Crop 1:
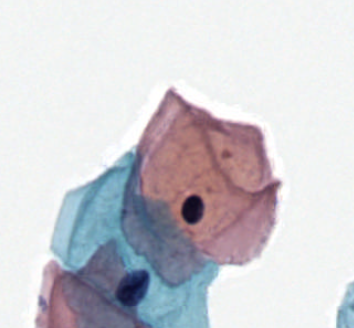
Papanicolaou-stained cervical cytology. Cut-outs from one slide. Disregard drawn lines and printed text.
Seen here: superficial squamous cell(s) (category: normal cellular component).
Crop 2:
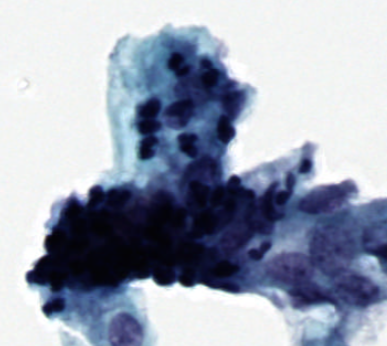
This shows neutrophil(s).
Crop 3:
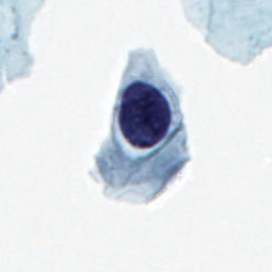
This shows atypical squamous cells, cannot exclude HSIL (ASC-H).
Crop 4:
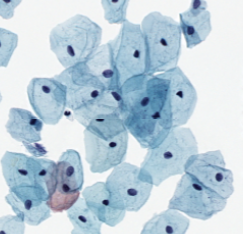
Intermediate squamous cell(s). Category: normal cellular component.
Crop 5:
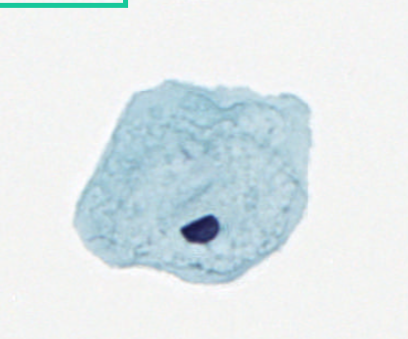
Intermediate squamous cell(s). Category: normal cellular component.
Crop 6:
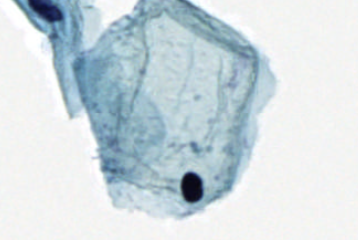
This shows superficial squamous cell(s).
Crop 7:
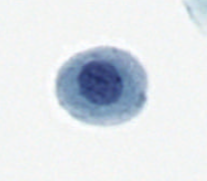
Parabasal cell(s).
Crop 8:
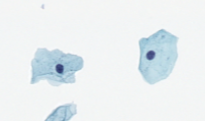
Intermediate squamous cell(s).